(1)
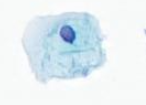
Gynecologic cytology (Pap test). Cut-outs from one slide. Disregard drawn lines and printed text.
Finding: intermediate squamous cell(s)
Category: normal cellular component
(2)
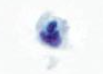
Finding: polymorphonuclear neutrophil(s)
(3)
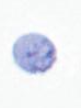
Finding: lymphocyte(s)
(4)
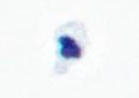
Finding: polymorphonuclear neutrophil(s)